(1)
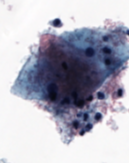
Cervical Pap test under the microscope.
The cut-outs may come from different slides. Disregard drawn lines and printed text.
Finding: Gardnerella vaginalis (shift in flora suggestive of bacterial vaginosis)
Category: organism
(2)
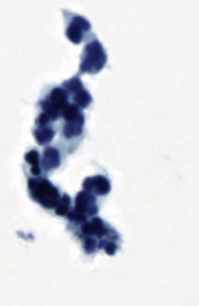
Finding: neutrophil(s)
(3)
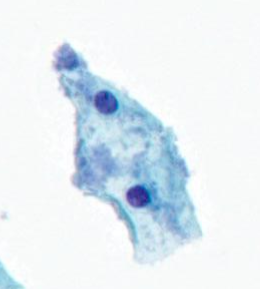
Finding: Gardnerella vaginalis (shift in flora suggestive of bacterial vaginosis)
Category: organism
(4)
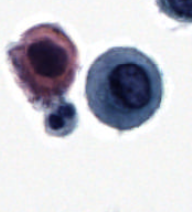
Finding: high-grade squamous intraepithelial lesion (HSIL)
Category: epithelial cell abnormality, squamous